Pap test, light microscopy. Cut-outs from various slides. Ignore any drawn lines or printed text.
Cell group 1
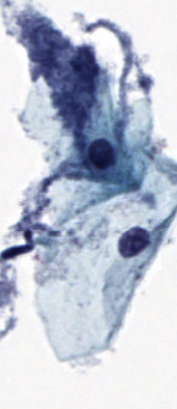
Gardnerella vaginalis.
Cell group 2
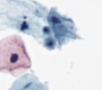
Read as Trichomonas vaginalis.